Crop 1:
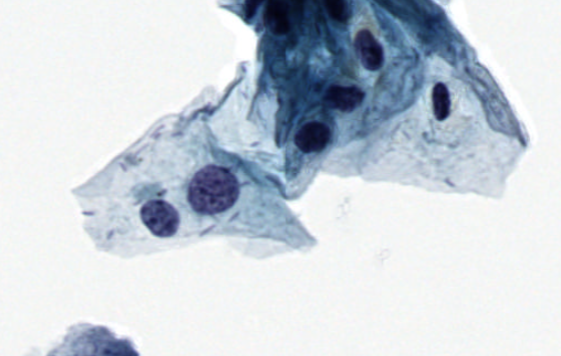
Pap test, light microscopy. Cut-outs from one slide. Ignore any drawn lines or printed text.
{"finding": "intermediate squamous cell(s)", "category": "normal cellular component"}
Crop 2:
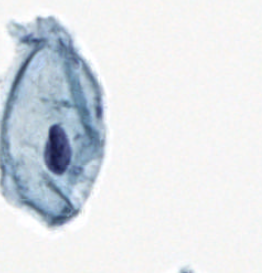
{"finding": "intermediate squamous cell(s)", "category": "normal cellular component"}
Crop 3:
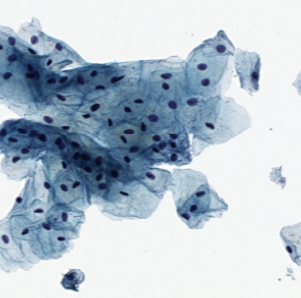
{"finding": "intermediate squamous cell(s)", "category": "normal cellular component"}
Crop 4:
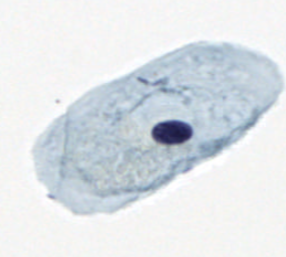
{"finding": "intermediate squamous cell(s)", "category": "normal cellular component"}
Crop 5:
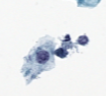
{"finding": "intermediate squamous cell(s)", "category": "normal cellular component"}
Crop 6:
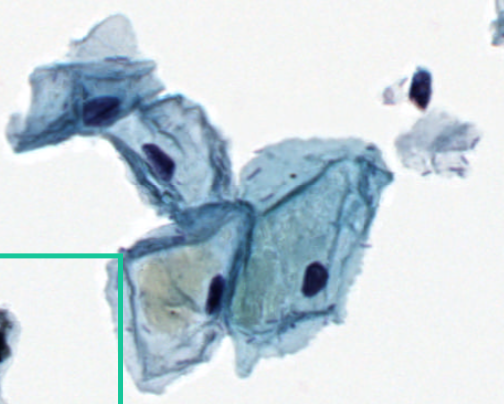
{"finding": "intermediate squamous cell(s)", "category": "normal cellular component"}
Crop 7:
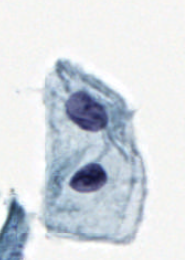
{"finding": "intermediate squamous cell(s)", "category": "normal cellular component"}
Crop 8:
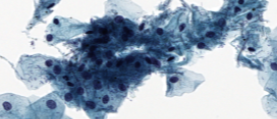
{"finding": "Candida spp.", "category": "organism"}